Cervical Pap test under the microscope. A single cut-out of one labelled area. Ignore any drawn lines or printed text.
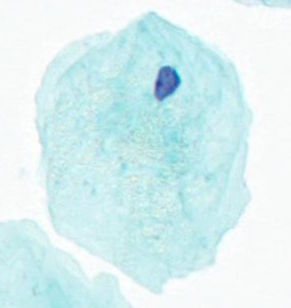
Intermediate squamous cell(s). Category: normal cellular component.